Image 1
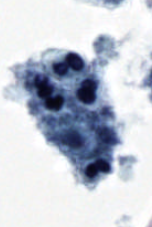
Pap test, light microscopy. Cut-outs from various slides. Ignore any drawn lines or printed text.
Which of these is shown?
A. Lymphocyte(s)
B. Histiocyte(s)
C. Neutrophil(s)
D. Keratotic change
C. Neutrophil(s)
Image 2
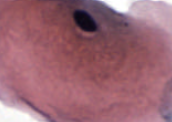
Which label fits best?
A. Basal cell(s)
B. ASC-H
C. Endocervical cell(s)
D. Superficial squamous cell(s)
D. Superficial squamous cell(s)